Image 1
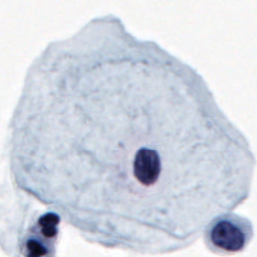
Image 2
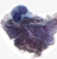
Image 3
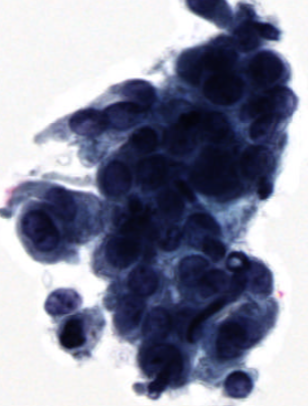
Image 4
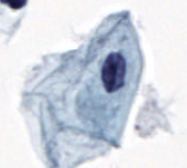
Papanicolaou-stained cervical cytology.
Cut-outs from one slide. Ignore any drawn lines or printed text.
Image 1: intermediate squamous cell(s)
Image 2: HSIL
Image 3: HSIL
Image 4: intermediate squamous cell(s)